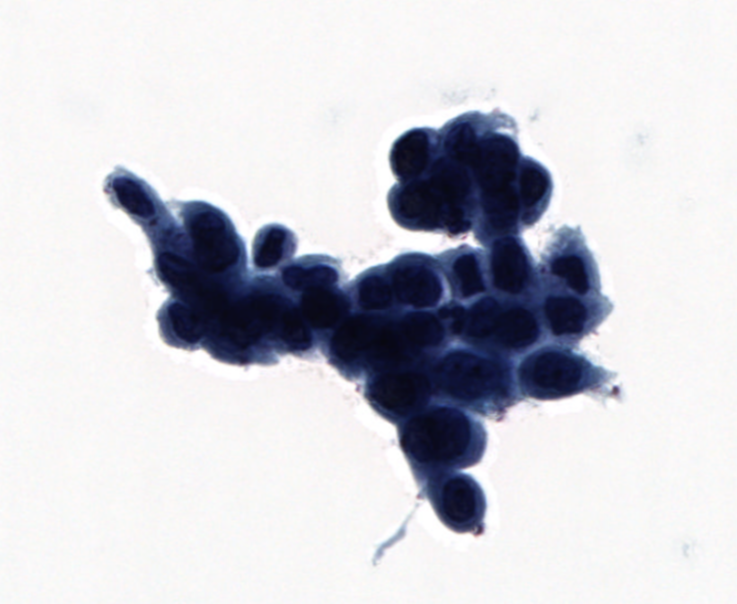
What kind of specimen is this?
Papanicolaou-stained cervical cytology.
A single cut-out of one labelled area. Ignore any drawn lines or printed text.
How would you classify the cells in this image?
This shows high-grade squamous intraepithelial lesion (HSIL).